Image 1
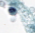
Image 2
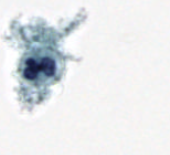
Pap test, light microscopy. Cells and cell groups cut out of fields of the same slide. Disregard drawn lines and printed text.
{"image_1": "neutrophil(s)", "image_2": "neutrophil(s)"}